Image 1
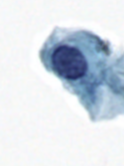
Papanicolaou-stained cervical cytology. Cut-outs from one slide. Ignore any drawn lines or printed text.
Interpretation: intermediate squamous cell(s).
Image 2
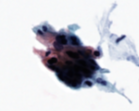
Atypical squamous cells, cannot exclude HSIL (ASC-H).
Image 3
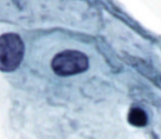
Seen here: intermediate squamous cell(s) (category: normal cellular component).
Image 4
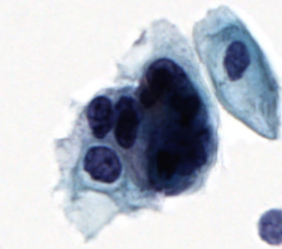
This shows atypical squamous cells, cannot exclude HSIL (ASC-H).
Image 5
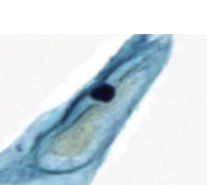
Superficial squamous cell(s).
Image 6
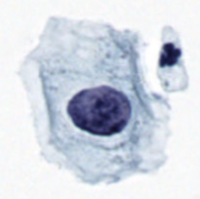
Low-grade squamous intraepithelial lesion (LSIL).
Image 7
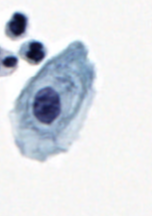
Intermediate squamous cell(s). Category: normal cellular component.
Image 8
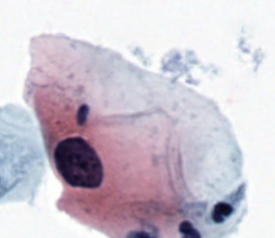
This shows ASC-US.